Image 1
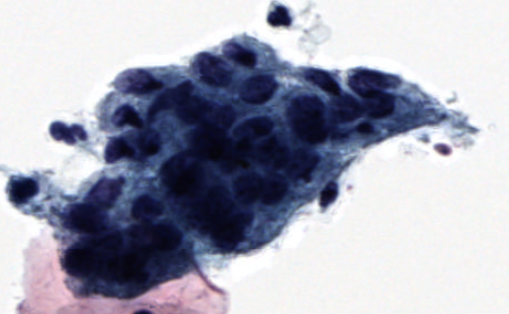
Cervical cytology, Papanicolaou stain.
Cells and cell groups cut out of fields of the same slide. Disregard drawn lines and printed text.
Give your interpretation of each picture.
The finding here is endocervical glandular cell(s).
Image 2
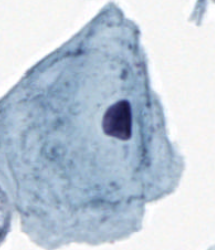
The finding here is intermediate squamous cell(s).
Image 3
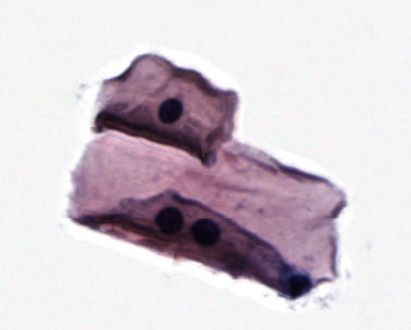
Superficial squamous cell(s).
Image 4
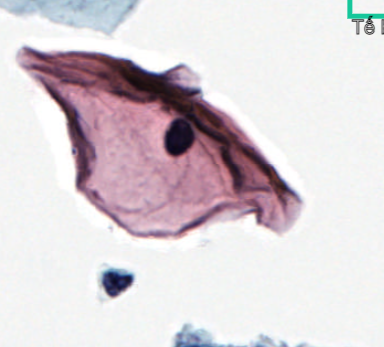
Read as ASC-US.
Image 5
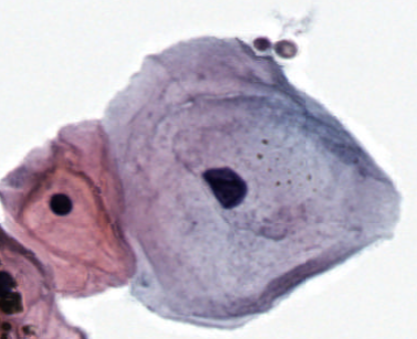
Superficial squamous cell(s). Category: normal cellular component.
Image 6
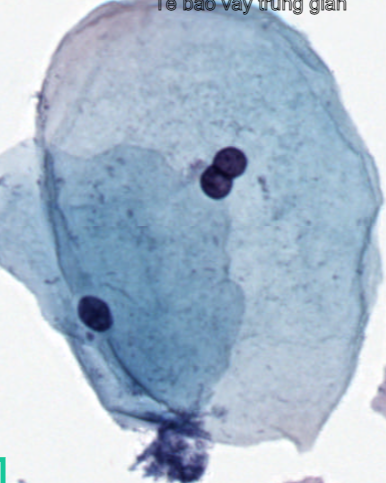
Interpretation: superficial squamous cell(s).